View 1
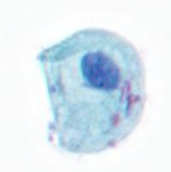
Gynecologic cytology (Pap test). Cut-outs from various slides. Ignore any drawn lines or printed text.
Interpretation: intermediate squamous cell(s).
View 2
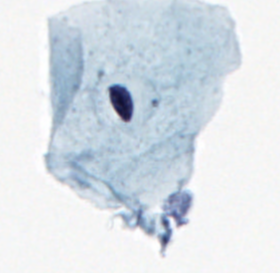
Read as intermediate squamous cell(s).
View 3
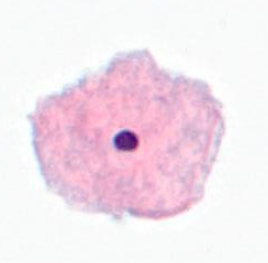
Superficial squamous cell(s). Category: normal cellular component.
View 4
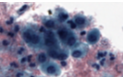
Interpretation: parabasal cell(s).
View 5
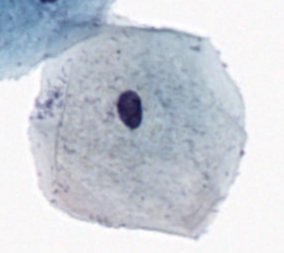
Read as superficial squamous cell(s).
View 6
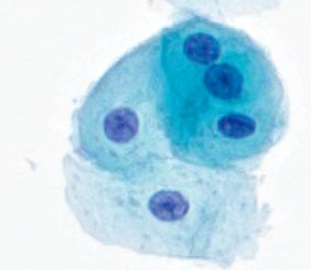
The finding here is intermediate squamous cell(s).
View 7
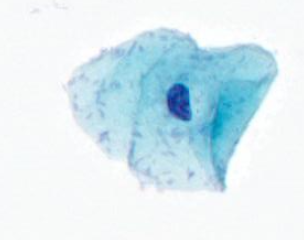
This shows superficial squamous cell(s).
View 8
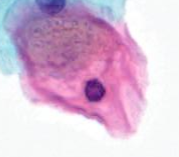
The finding here is superficial squamous cell(s).